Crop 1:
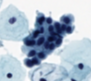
Papanicolaou-stained cervical cytology.
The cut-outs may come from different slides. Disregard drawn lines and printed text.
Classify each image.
Seen here: squamous metaplasia (category: non-neoplastic finding).
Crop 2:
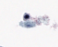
This shows Trichomonas vaginalis.
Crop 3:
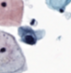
Seen here: low-grade squamous intraepithelial lesion (LSIL) (category: epithelial cell abnormality, squamous).
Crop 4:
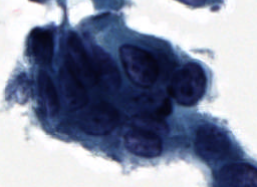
High-grade squamous intraepithelial lesion (HSIL).